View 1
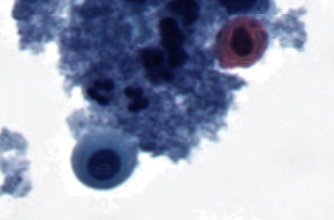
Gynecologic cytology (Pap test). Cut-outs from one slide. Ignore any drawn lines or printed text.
Finding: parabasal cell(s)
Category: normal cellular component
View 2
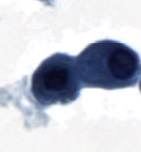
Finding: basal cell(s)
Category: normal cellular component
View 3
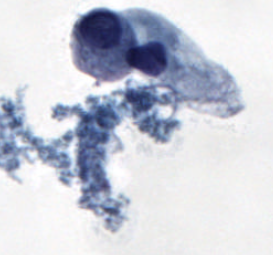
Finding: parabasal cell(s)
Category: normal cellular component